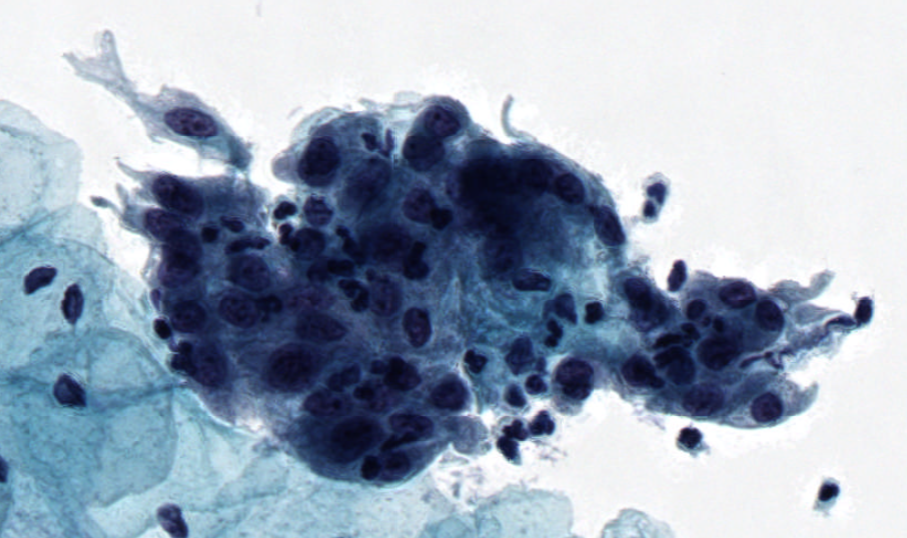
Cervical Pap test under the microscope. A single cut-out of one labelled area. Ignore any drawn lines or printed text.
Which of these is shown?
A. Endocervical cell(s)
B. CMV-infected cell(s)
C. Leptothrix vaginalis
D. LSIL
A. Endocervical cell(s)